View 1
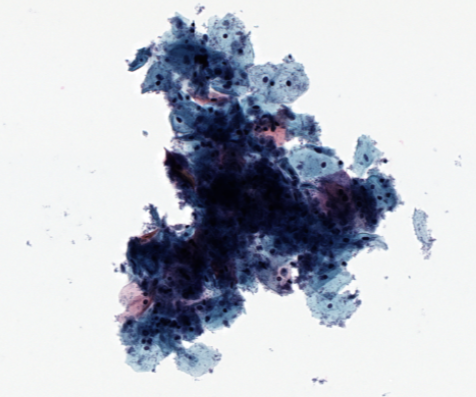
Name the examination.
Cervical Pap test under the microscope.
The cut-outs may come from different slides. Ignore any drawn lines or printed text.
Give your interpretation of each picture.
Shift in flora suggestive of bacterial vaginosis. Category: organism.
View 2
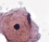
Interpretation: superficial squamous cell(s).
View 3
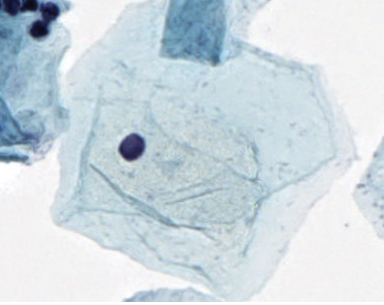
This shows superficial squamous cell(s).
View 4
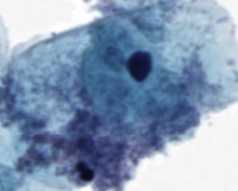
The finding here is shift in flora suggestive of bacterial vaginosis.
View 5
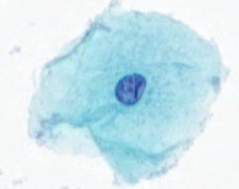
Seen here: intermediate squamous cell(s) (category: normal cellular component).
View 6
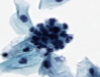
Polymorphonuclear neutrophil(s).
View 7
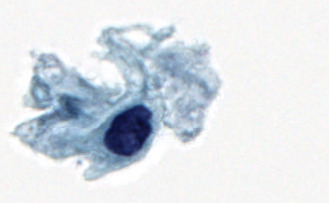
Seen here: atypical squamous cells of undetermined significance (ASC-US) (category: epithelial cell abnormality, squamous).
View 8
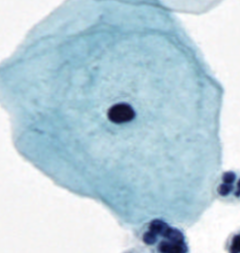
The finding here is superficial squamous cell(s).